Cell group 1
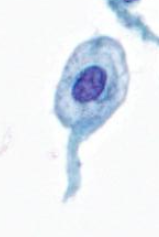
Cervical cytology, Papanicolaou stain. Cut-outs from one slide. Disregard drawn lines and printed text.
This shows squamous metaplasia.
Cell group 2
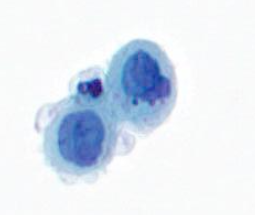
Read as HSIL.
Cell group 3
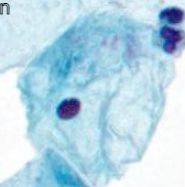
Seen here: superficial squamous cell(s) (category: normal cellular component).
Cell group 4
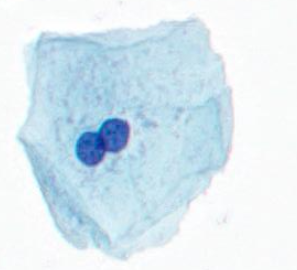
Atypical squamous cells of undetermined significance (ASC-US). Category: epithelial cell abnormality, squamous.
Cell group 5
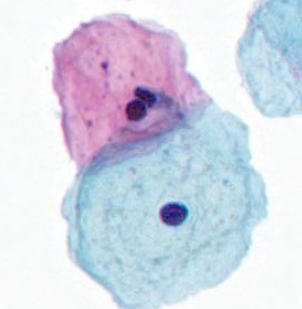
The finding here is superficial squamous cell(s).
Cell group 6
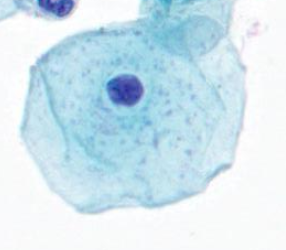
This shows intermediate squamous cell(s).